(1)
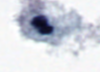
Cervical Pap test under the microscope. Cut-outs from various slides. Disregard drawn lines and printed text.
This shows polymorphonuclear neutrophil(s).
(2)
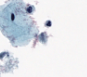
The finding here is Trichomonas vaginalis.
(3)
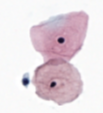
Superficial squamous cell(s).
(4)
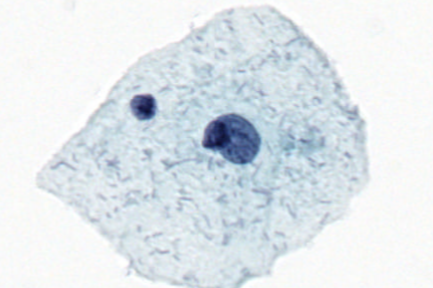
Interpretation: Gardnerella vaginalis (shift in flora suggestive of bacterial vaginosis).
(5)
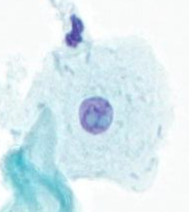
Interpretation: intermediate squamous cell(s).
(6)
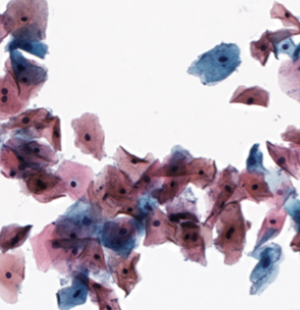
Read as fungal organisms morphologically consistent with Candida spp.